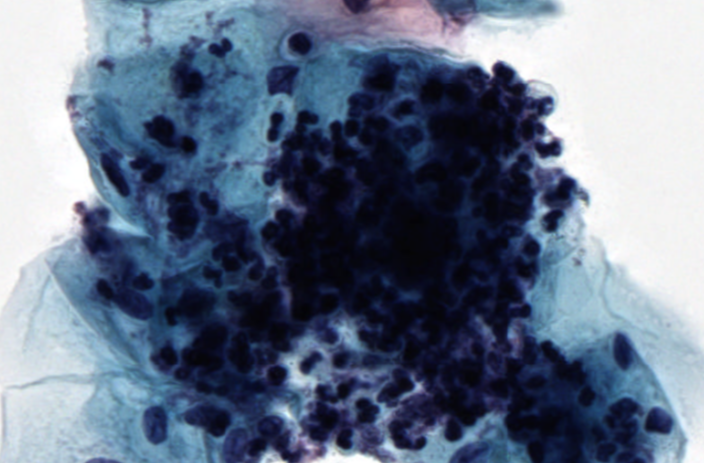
Papanicolaou-stained cervical cytology.
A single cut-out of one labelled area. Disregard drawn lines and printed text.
Interpretation: Candida spp.